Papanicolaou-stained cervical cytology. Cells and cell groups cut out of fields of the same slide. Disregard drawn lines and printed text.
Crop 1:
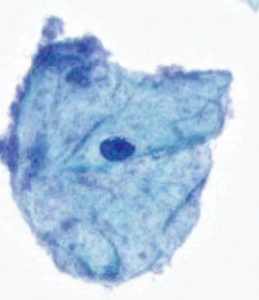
{"finding": "Gardnerella vaginalis", "category": "organism"}
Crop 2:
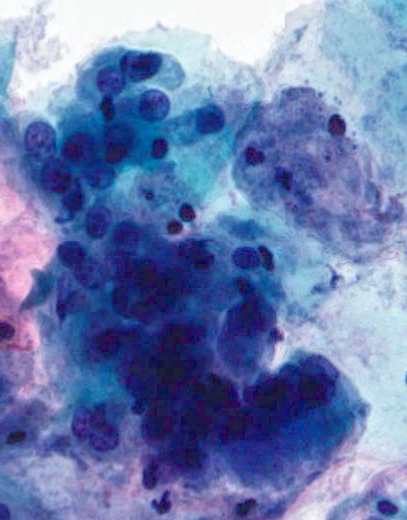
{"finding": "endocervical cell(s)", "category": "normal cellular component"}
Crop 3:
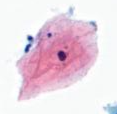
{"finding": "superficial squamous cell(s)", "category": "normal cellular component"}
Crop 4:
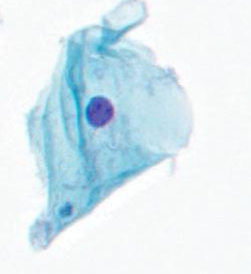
{"finding": "intermediate squamous cell(s)", "category": "normal cellular component"}
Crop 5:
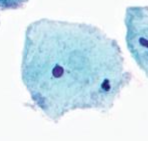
{"finding": "superficial squamous cell(s)", "category": "normal cellular component"}
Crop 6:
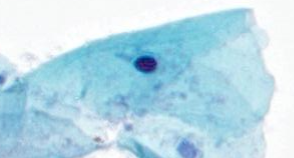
{"finding": "superficial squamous cell(s)", "category": "normal cellular component"}
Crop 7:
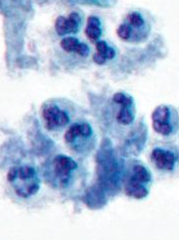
{"finding": "neutrophil(s)"}
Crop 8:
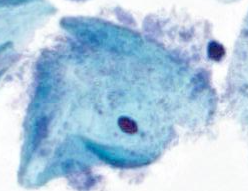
{"finding": "Gardnerella vaginalis", "category": "organism"}